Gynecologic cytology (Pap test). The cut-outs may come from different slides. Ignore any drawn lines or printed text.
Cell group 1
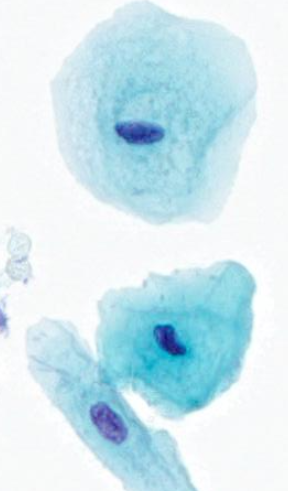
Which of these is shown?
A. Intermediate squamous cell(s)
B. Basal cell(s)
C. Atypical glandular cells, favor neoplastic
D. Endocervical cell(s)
A. Intermediate squamous cell(s)
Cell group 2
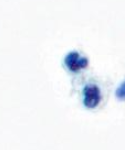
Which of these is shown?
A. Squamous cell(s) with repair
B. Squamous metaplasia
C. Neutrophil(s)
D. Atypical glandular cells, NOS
C. Neutrophil(s)